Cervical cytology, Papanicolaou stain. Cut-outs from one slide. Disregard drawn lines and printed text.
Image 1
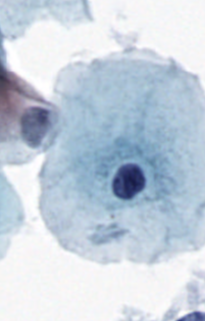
Finding: intermediate squamous cell(s)
Category: normal cellular component
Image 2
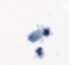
Finding: Trichomonas vaginalis
Category: organism